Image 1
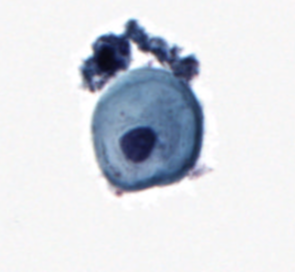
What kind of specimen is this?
Cervical Pap test under the microscope.
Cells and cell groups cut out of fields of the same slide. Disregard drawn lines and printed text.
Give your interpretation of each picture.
Interpretation: atypical squamous cells of undetermined significance (ASC-US).
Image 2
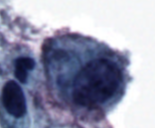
This shows atypical squamous cells, cannot exclude HSIL (ASC-H).
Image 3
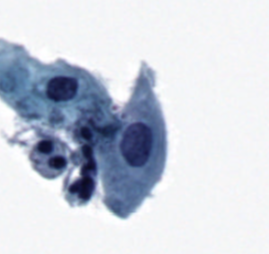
Seen here: squamous metaplasia (category: non-neoplastic finding).
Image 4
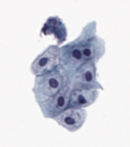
Intermediate squamous cell(s).